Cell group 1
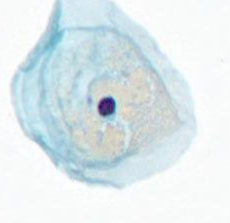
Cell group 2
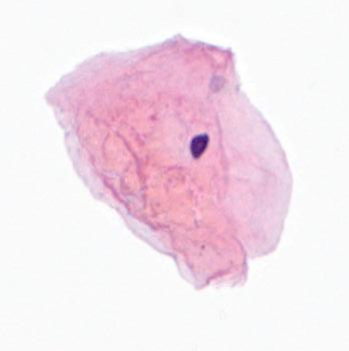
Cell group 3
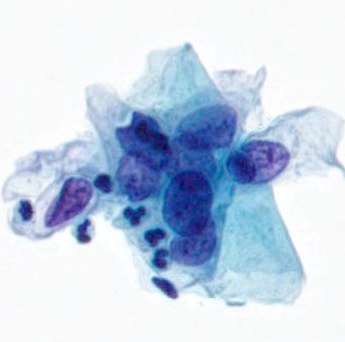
Pap test, light microscopy.
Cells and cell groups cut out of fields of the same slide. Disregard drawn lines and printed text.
Cell group 1: superficial squamous cell(s)
Cell group 2: superficial squamous cell(s)
Cell group 3: low-grade squamous intraepithelial lesion (LSIL)